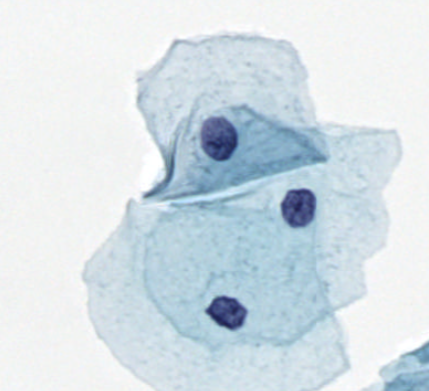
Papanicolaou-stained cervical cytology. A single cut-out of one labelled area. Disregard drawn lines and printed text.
{"finding": "intermediate squamous cell(s)", "category": "normal cellular component"}